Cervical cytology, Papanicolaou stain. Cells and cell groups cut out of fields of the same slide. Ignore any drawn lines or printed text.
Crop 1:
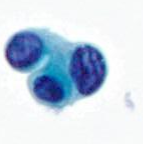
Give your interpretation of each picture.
Seen here: high-grade squamous intraepithelial lesion (HSIL) (category: epithelial cell abnormality, squamous).
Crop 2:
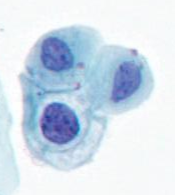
Seen here: high-grade squamous intraepithelial lesion (HSIL) (category: epithelial cell abnormality, squamous).
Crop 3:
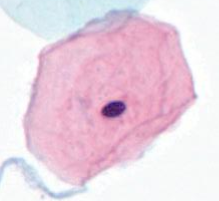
Superficial squamous cell(s).
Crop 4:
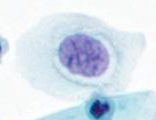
Read as low-grade squamous intraepithelial lesion (LSIL).
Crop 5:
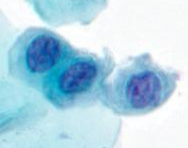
This shows high-grade squamous intraepithelial lesion (HSIL).
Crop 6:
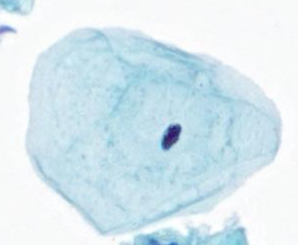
Superficial squamous cell(s).